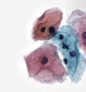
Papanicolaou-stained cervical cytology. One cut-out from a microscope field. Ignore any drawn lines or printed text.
Superficial squamous cell(s).